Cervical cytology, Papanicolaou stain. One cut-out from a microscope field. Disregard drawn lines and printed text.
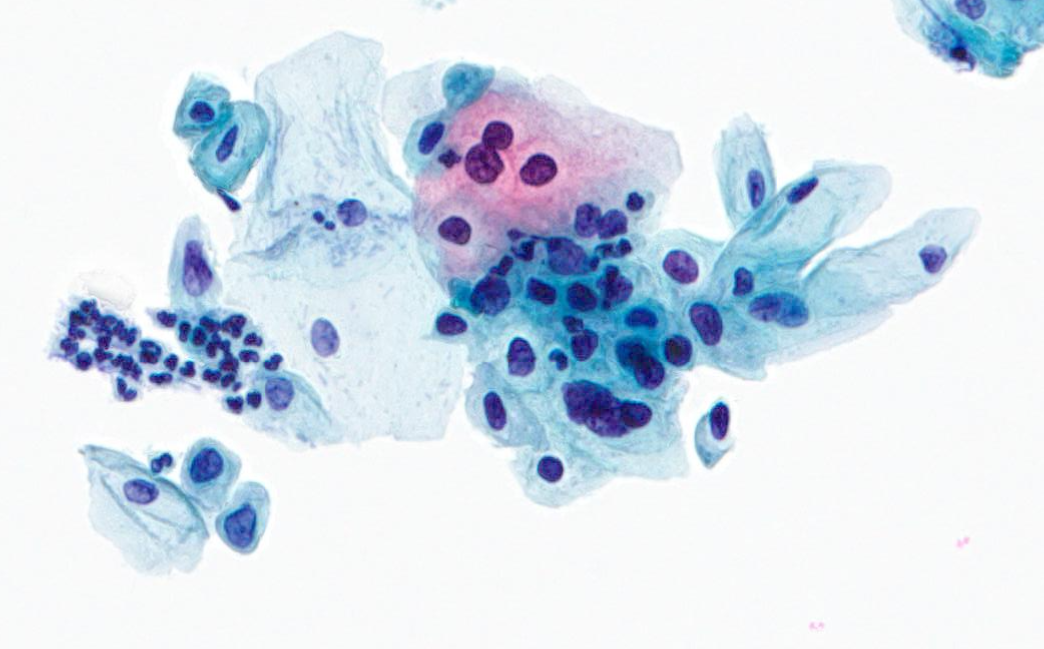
Interpretation: ASC-US.